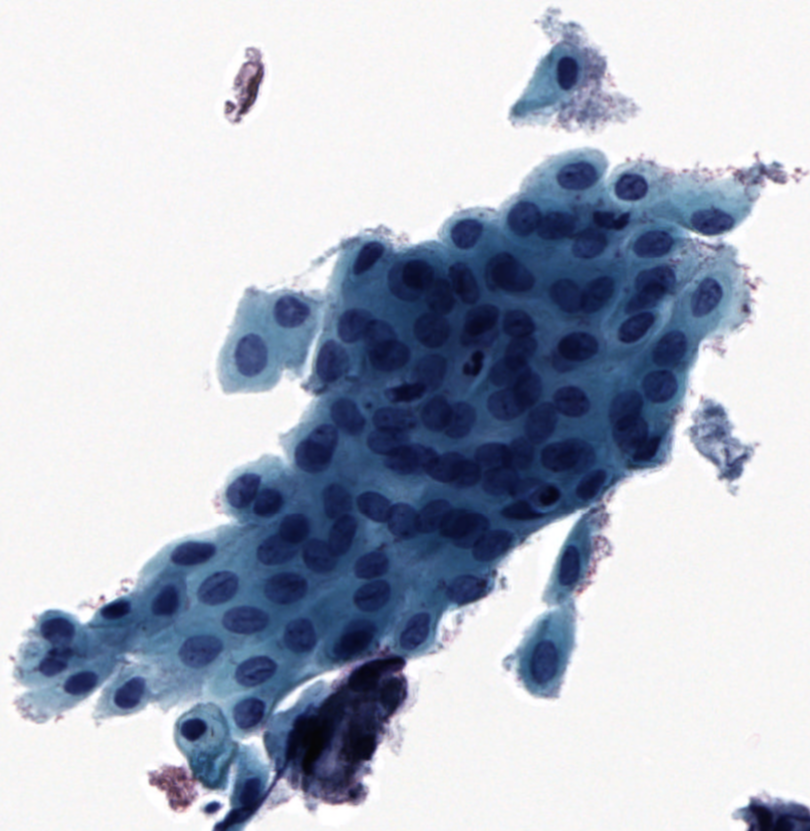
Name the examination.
Papanicolaou-stained cervical cytology.
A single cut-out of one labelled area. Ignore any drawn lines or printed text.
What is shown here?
This shows squamous metaplasia.